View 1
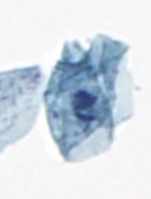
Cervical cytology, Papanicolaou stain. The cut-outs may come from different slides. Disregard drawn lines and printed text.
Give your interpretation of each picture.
Read as intermediate squamous cell(s).
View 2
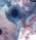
Interpretation: squamous metaplasia.
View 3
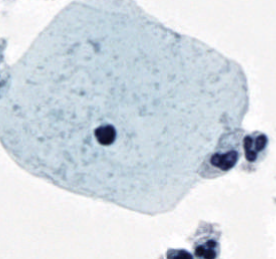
Read as superficial squamous cell(s).